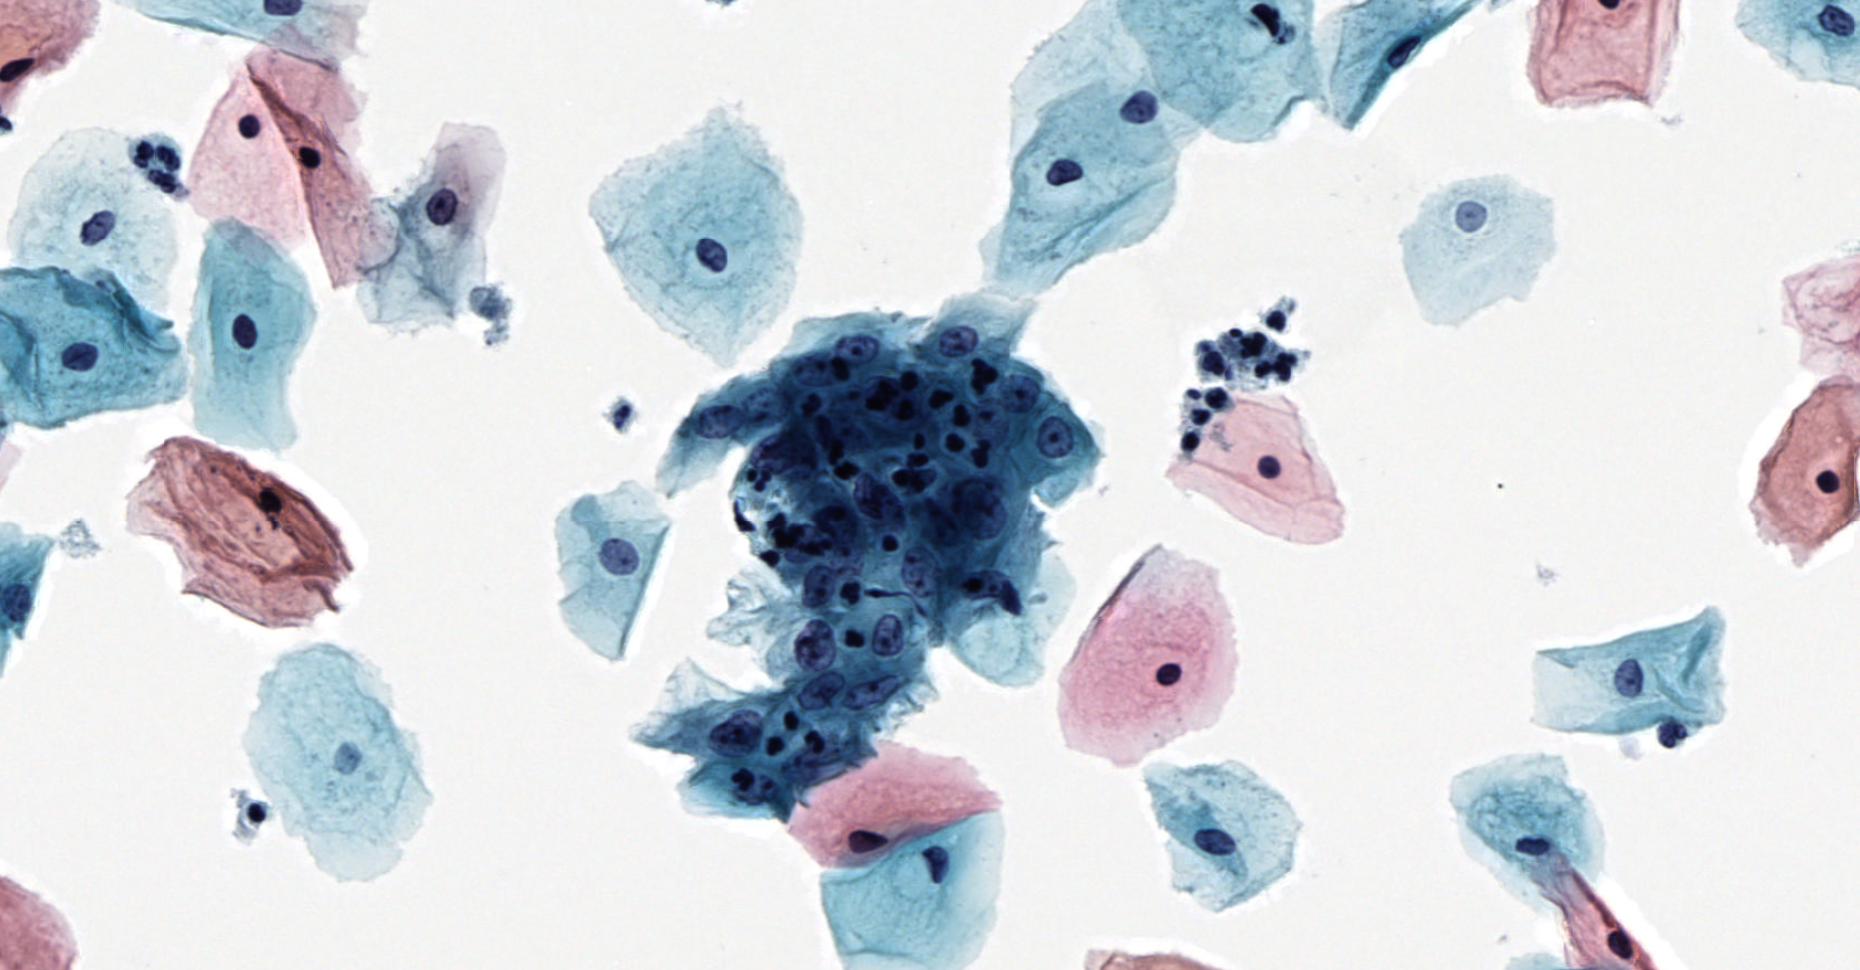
Cervical cytology, Papanicolaou stain.
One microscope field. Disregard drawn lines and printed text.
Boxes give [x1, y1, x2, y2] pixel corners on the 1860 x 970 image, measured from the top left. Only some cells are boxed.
- [108, 206, 405, 504]: intermediate squamous cell(s)
- [197, 647, 502, 916]: intermediate squamous cell(s)
- [957, 47, 1222, 267]: intermediate squamous cell(s)
- [1147, 708, 1367, 941]: intermediate squamous cell(s)
- [1149, 364, 1385, 592]: superficial squamous cell(s)
- [1516, 563, 1758, 810]: intermediate squamous cell(s)
- [1701, 357, 1853, 547]: superficial squamous cell(s)